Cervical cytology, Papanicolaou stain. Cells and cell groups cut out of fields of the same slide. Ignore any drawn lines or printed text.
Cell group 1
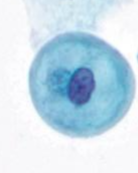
This shows squamous metaplasia.
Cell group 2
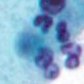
Trichomonas vaginalis. Category: organism.
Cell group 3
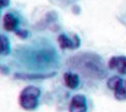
Seen here: Trichomonas vaginalis (category: organism).
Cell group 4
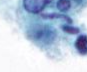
Seen here: Trichomonas vaginalis (category: organism).
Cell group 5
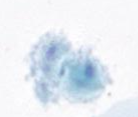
This shows Trichomonas vaginalis.
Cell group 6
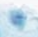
Trichomonas vaginalis.